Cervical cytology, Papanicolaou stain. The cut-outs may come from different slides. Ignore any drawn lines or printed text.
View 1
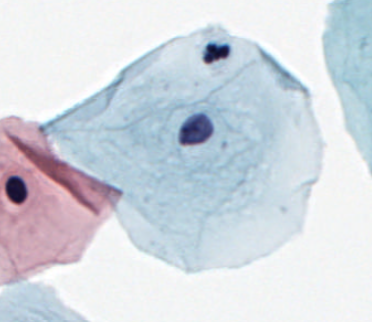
Read as intermediate squamous cell(s).
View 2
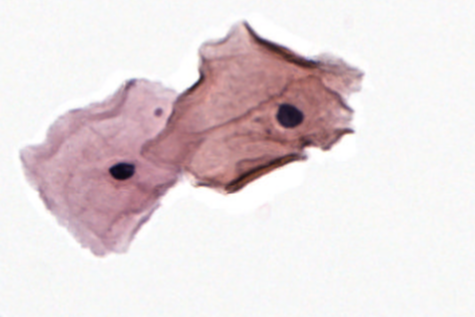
Seen here: superficial squamous cell(s) (category: normal cellular component).
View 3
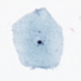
Superficial squamous cell(s).
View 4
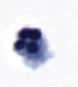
Read as neutrophil(s).
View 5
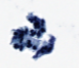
The finding here is neutrophil(s).